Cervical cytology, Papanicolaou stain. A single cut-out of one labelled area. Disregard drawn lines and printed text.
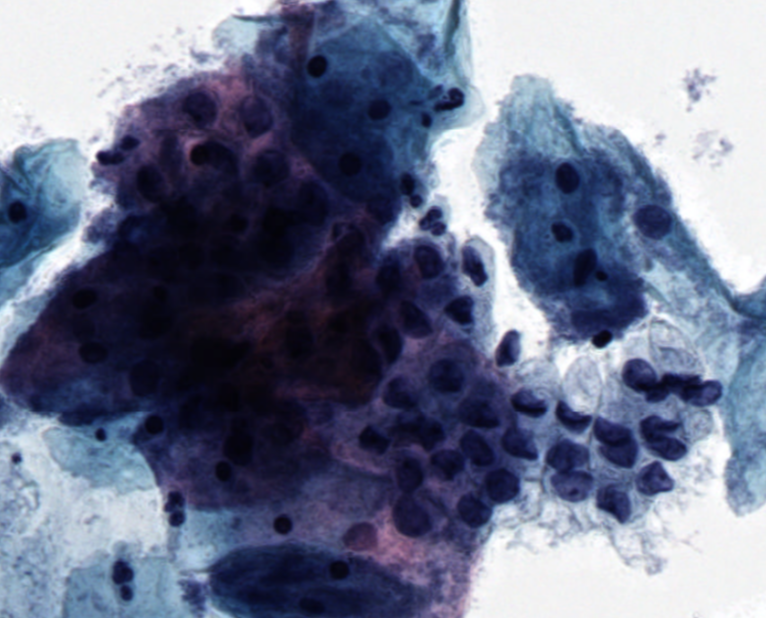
Endocervical glandular cell(s).